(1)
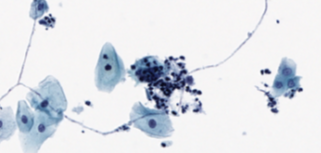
Pap test, light microscopy.
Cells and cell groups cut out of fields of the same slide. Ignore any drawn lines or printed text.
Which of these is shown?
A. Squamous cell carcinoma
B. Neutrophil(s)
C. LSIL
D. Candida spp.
D. Candida spp.
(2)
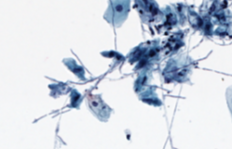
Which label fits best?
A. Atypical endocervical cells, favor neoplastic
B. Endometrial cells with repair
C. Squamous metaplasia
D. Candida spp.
D. Candida spp.